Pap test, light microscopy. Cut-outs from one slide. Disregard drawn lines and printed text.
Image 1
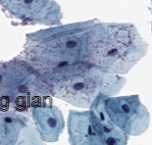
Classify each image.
Read as intermediate squamous cell(s).
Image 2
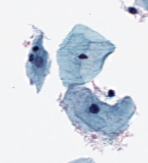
This shows intermediate squamous cell(s).
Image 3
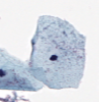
Intermediate squamous cell(s). Category: normal cellular component.